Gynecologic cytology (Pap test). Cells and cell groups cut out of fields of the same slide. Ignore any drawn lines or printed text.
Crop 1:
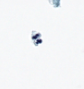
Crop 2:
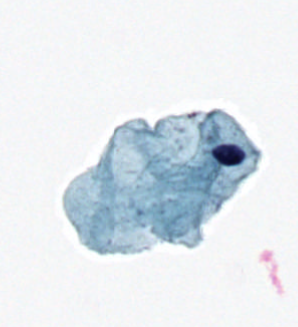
Crop 1: polymorphonuclear neutrophil(s)
Crop 2: intermediate squamous cell(s)